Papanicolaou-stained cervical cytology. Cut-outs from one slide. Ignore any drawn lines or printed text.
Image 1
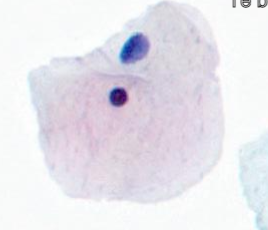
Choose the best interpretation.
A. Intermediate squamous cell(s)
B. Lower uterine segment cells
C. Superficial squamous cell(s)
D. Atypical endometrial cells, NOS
C. Superficial squamous cell(s)
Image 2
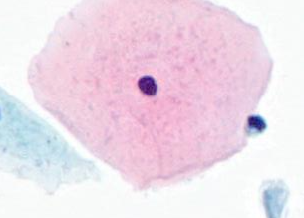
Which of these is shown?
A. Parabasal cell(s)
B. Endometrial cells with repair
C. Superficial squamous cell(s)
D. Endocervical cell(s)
C. Superficial squamous cell(s)